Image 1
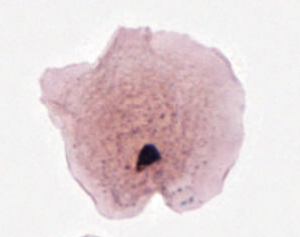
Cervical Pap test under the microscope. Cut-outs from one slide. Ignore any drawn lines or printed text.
{"finding": "superficial squamous cell(s)", "category": "normal cellular component"}
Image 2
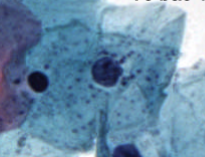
{"finding": "intermediate squamous cell(s)", "category": "normal cellular component"}
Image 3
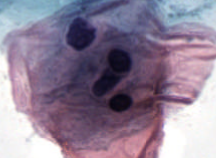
{"finding": "superficial squamous cell(s)", "category": "normal cellular component"}
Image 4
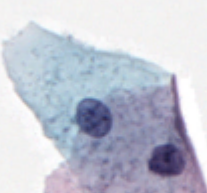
{"finding": "intermediate squamous cell(s)", "category": "normal cellular component"}